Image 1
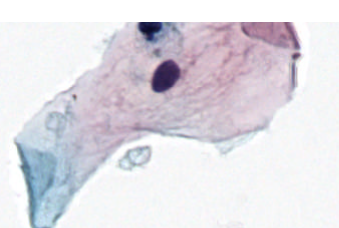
Gynecologic cytology (Pap test).
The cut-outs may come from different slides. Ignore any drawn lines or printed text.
This shows superficial squamous cell(s).
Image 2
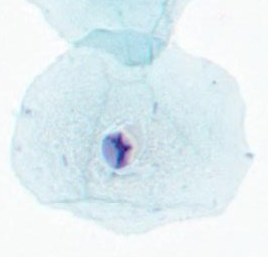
Read as intermediate squamous cell(s).
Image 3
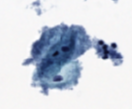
Gardnerella vaginalis. Category: organism.
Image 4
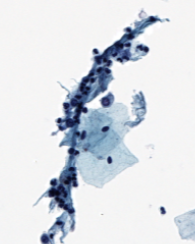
The finding here is polymorphonuclear neutrophil(s).
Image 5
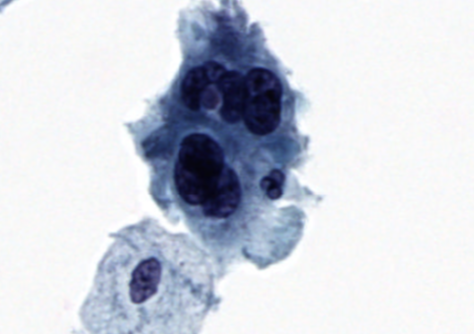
HSIL.